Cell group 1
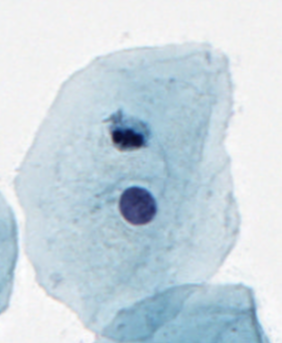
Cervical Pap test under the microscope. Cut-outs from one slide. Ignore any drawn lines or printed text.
Finding: intermediate squamous cell(s)
Category: normal cellular component
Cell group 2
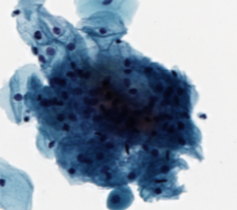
Finding: intermediate squamous cell(s)
Category: normal cellular component
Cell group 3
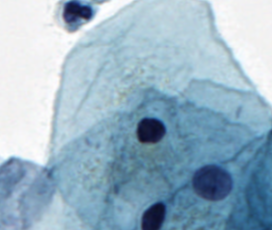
Finding: superficial squamous cell(s)
Category: normal cellular component